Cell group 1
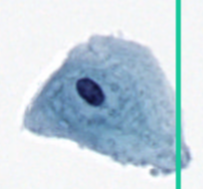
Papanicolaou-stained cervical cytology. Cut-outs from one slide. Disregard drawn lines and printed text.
Finding: intermediate squamous cell(s)
Category: normal cellular component
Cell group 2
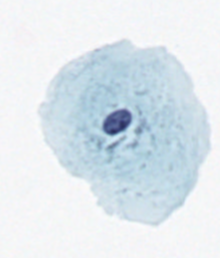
Finding: intermediate squamous cell(s)
Category: normal cellular component
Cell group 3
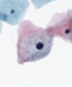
Finding: intermediate squamous cell(s)
Category: normal cellular component
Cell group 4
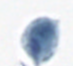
Finding: Trichomonas vaginalis
Category: organism
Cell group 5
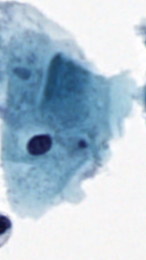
Finding: intermediate squamous cell(s)
Category: normal cellular component
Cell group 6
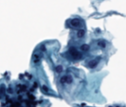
Finding: squamous cell(s) with repair
Category: non-neoplastic finding
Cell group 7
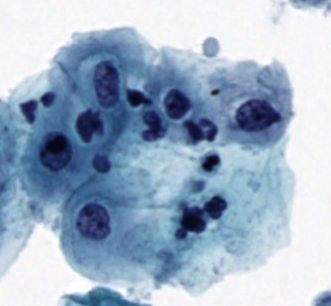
Finding: ASC-US
Category: epithelial cell abnormality, squamous
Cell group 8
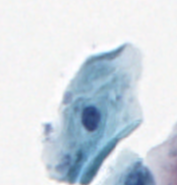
Finding: intermediate squamous cell(s)
Category: normal cellular component